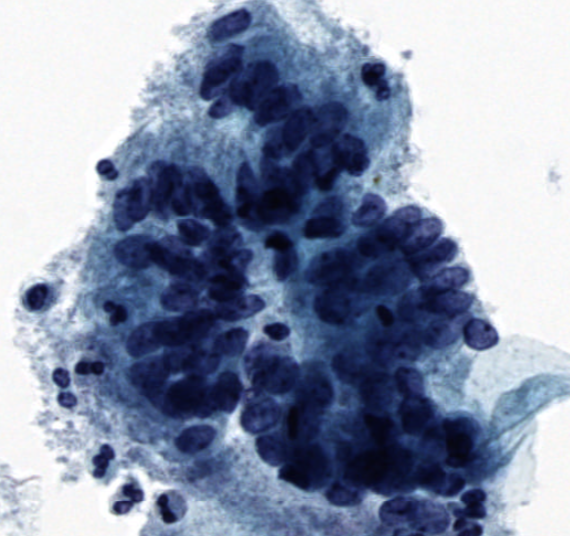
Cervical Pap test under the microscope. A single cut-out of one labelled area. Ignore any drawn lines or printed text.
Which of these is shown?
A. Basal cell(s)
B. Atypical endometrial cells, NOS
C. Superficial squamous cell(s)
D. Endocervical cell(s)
D. Endocervical cell(s)